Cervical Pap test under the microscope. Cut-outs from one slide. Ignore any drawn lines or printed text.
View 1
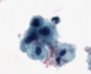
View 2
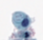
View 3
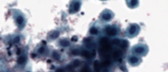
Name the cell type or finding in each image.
View 1: parabasal cell(s)
View 2: parabasal cell(s)
View 3: basal cell(s)